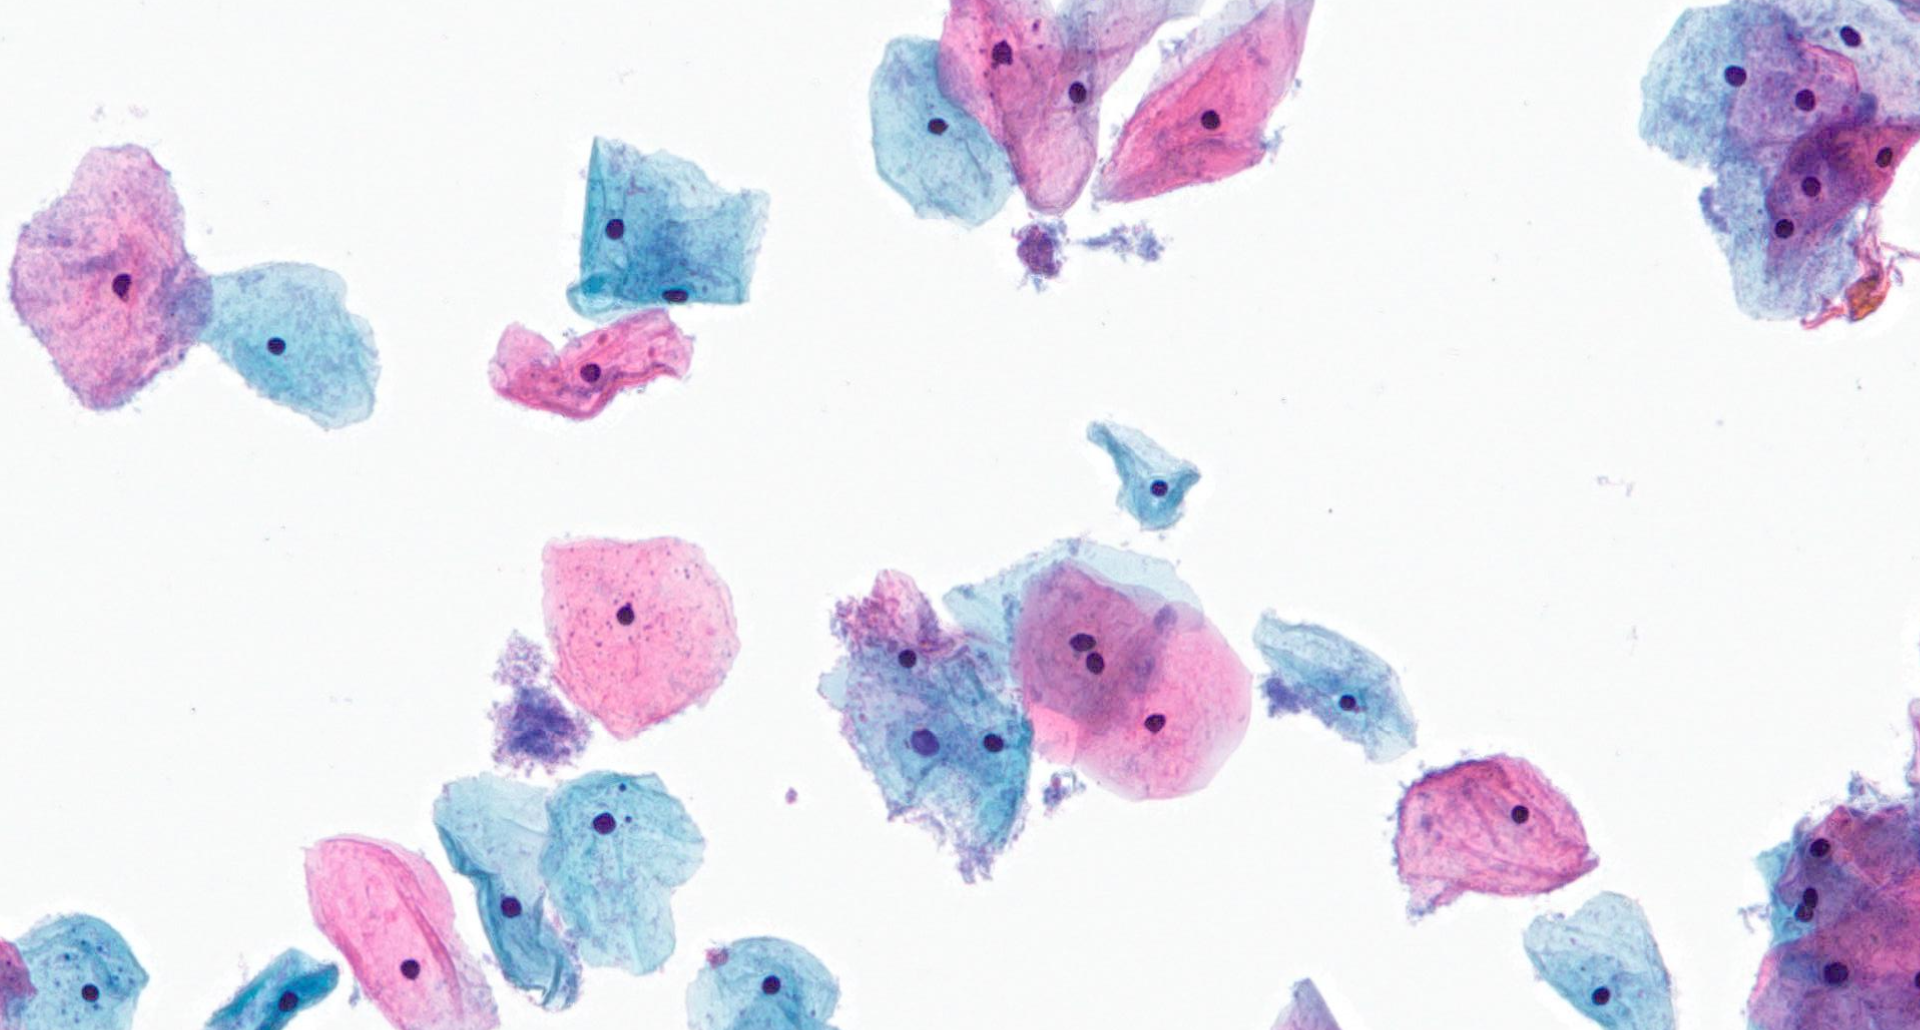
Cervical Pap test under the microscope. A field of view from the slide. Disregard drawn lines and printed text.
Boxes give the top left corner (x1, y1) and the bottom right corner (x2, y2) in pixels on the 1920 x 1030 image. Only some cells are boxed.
- x1=4, y1=123, x2=229, y2=438: Gardnerella vaginalis
- x1=510, y1=527, x2=813, y2=768: superficial squamous cell(s)
- x1=1384, y1=744, x2=1627, y2=926: Gardnerella vaginalis